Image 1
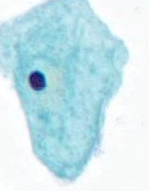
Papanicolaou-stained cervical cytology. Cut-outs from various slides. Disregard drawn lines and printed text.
Superficial squamous cell(s). Category: normal cellular component.
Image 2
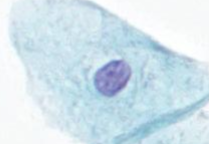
Intermediate squamous cell(s).
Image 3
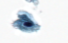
Read as squamous metaplasia.